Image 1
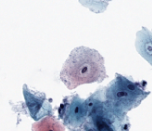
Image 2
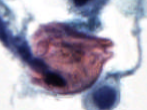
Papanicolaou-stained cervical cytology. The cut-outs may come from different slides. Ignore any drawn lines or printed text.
Image 1: squamous cell(s) with a perinuclear halo
Image 2: superficial squamous cell(s)